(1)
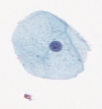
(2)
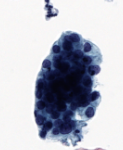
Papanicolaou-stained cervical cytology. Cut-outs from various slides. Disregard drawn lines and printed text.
Image 1: intermediate squamous cell(s)
Image 2: high-grade squamous intraepithelial lesion (HSIL)